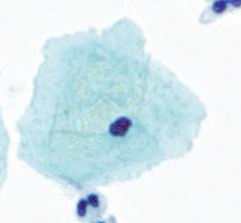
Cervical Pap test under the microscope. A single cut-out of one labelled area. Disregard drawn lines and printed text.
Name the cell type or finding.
Superficial squamous cell(s).